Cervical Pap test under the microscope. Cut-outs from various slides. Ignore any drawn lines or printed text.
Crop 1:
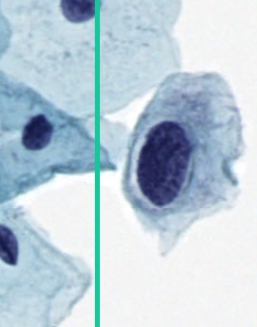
Low-grade squamous intraepithelial lesion (LSIL). Category: epithelial cell abnormality, squamous.
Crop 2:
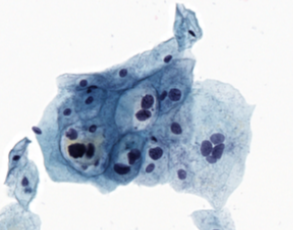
Low-grade squamous intraepithelial lesion (LSIL).
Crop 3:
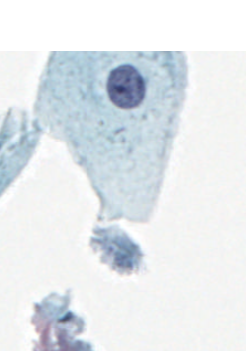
Intermediate squamous cell(s).
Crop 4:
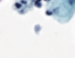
Interpretation: Trichomonas vaginalis.
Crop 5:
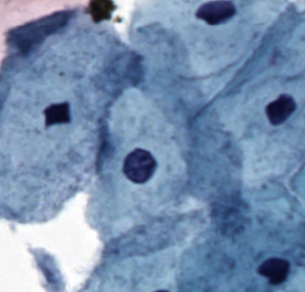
Interpretation: intermediate squamous cell(s).
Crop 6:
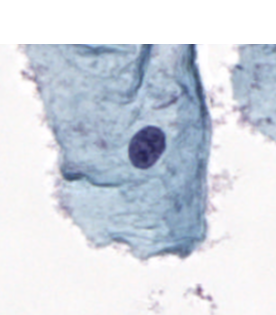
Seen here: intermediate squamous cell(s) (category: normal cellular component).
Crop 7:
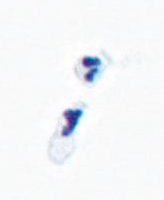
The finding here is neutrophil(s).
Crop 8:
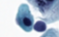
Seen here: atypical squamous cells, cannot exclude HSIL (ASC-H) (category: epithelial cell abnormality, squamous).